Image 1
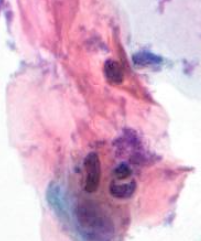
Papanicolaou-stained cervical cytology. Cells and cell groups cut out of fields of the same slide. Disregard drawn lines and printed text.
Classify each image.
Seen here: superficial squamous cell(s) (category: normal cellular component).
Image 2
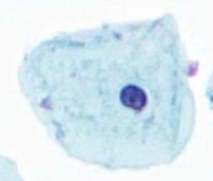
Read as superficial squamous cell(s).
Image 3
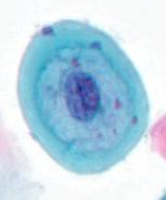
Squamous cell(s) with a perinuclear halo.
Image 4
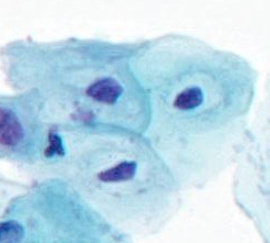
Superficial squamous cell(s). Category: normal cellular component.
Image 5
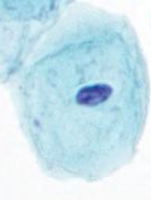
Interpretation: superficial squamous cell(s).